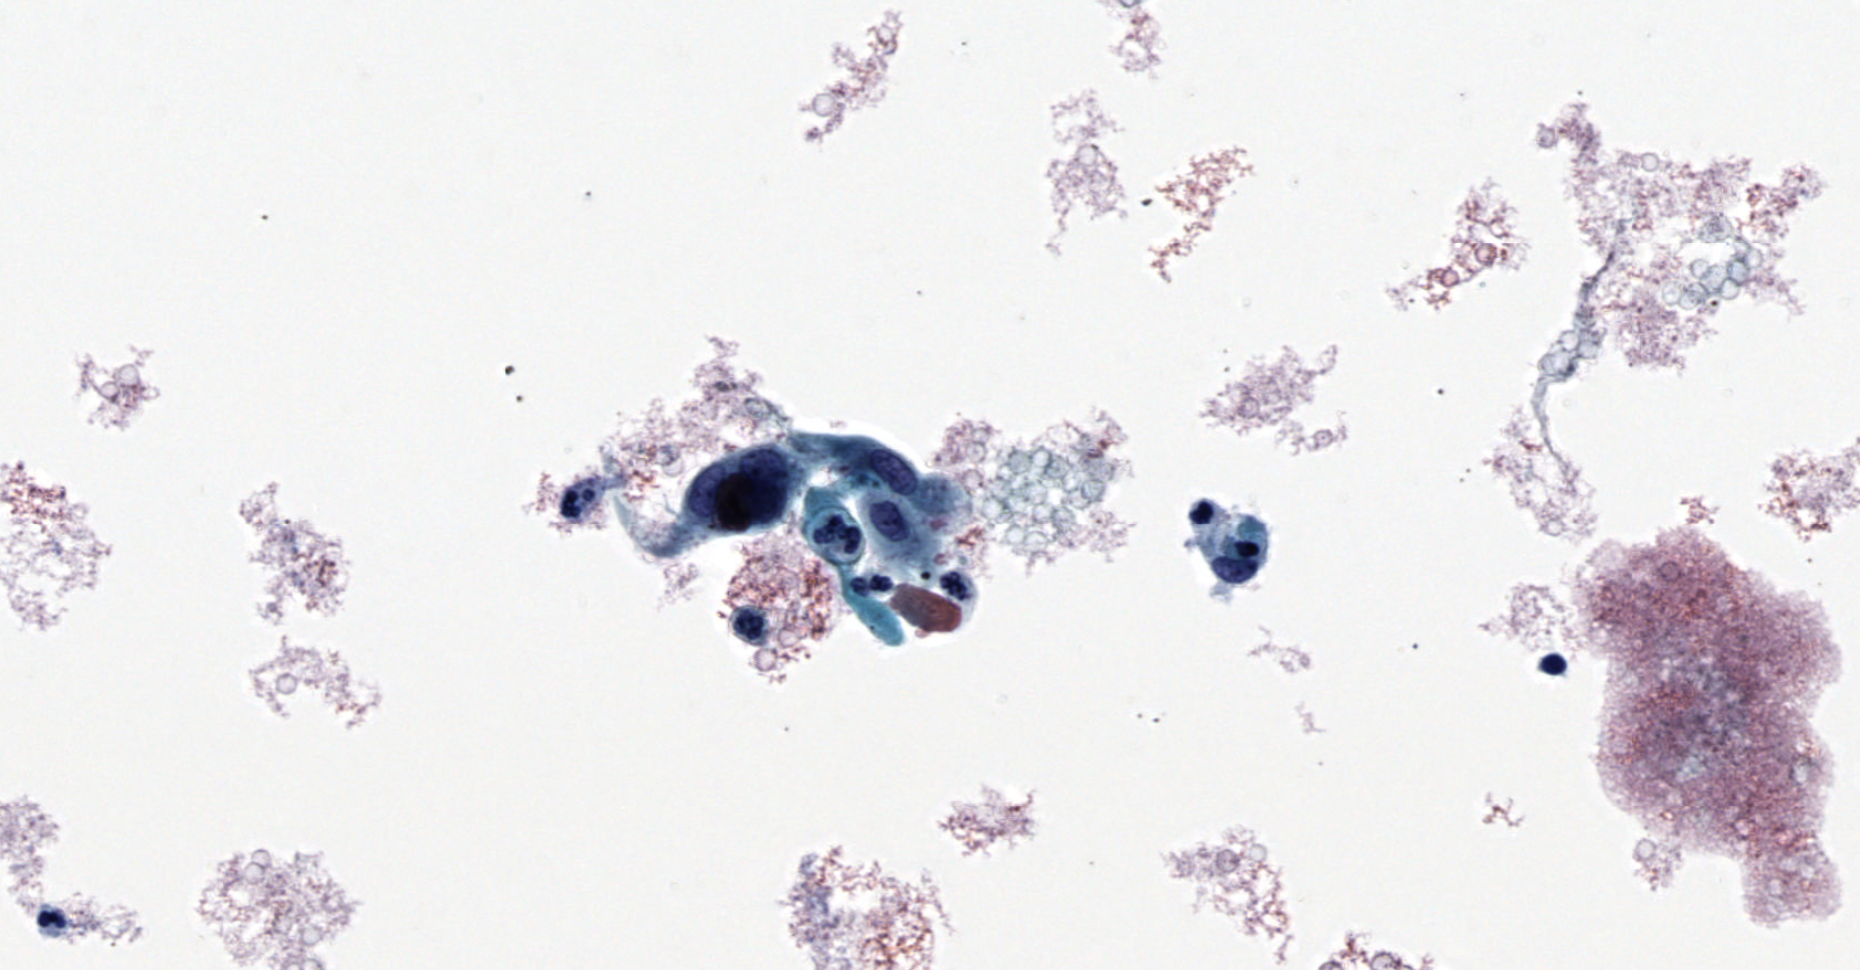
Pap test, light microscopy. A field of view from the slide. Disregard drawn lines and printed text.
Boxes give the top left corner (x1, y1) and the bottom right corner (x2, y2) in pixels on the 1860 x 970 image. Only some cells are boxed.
1. Lymphocyte(s): x1=1498, y1=574, x2=1667, y2=760